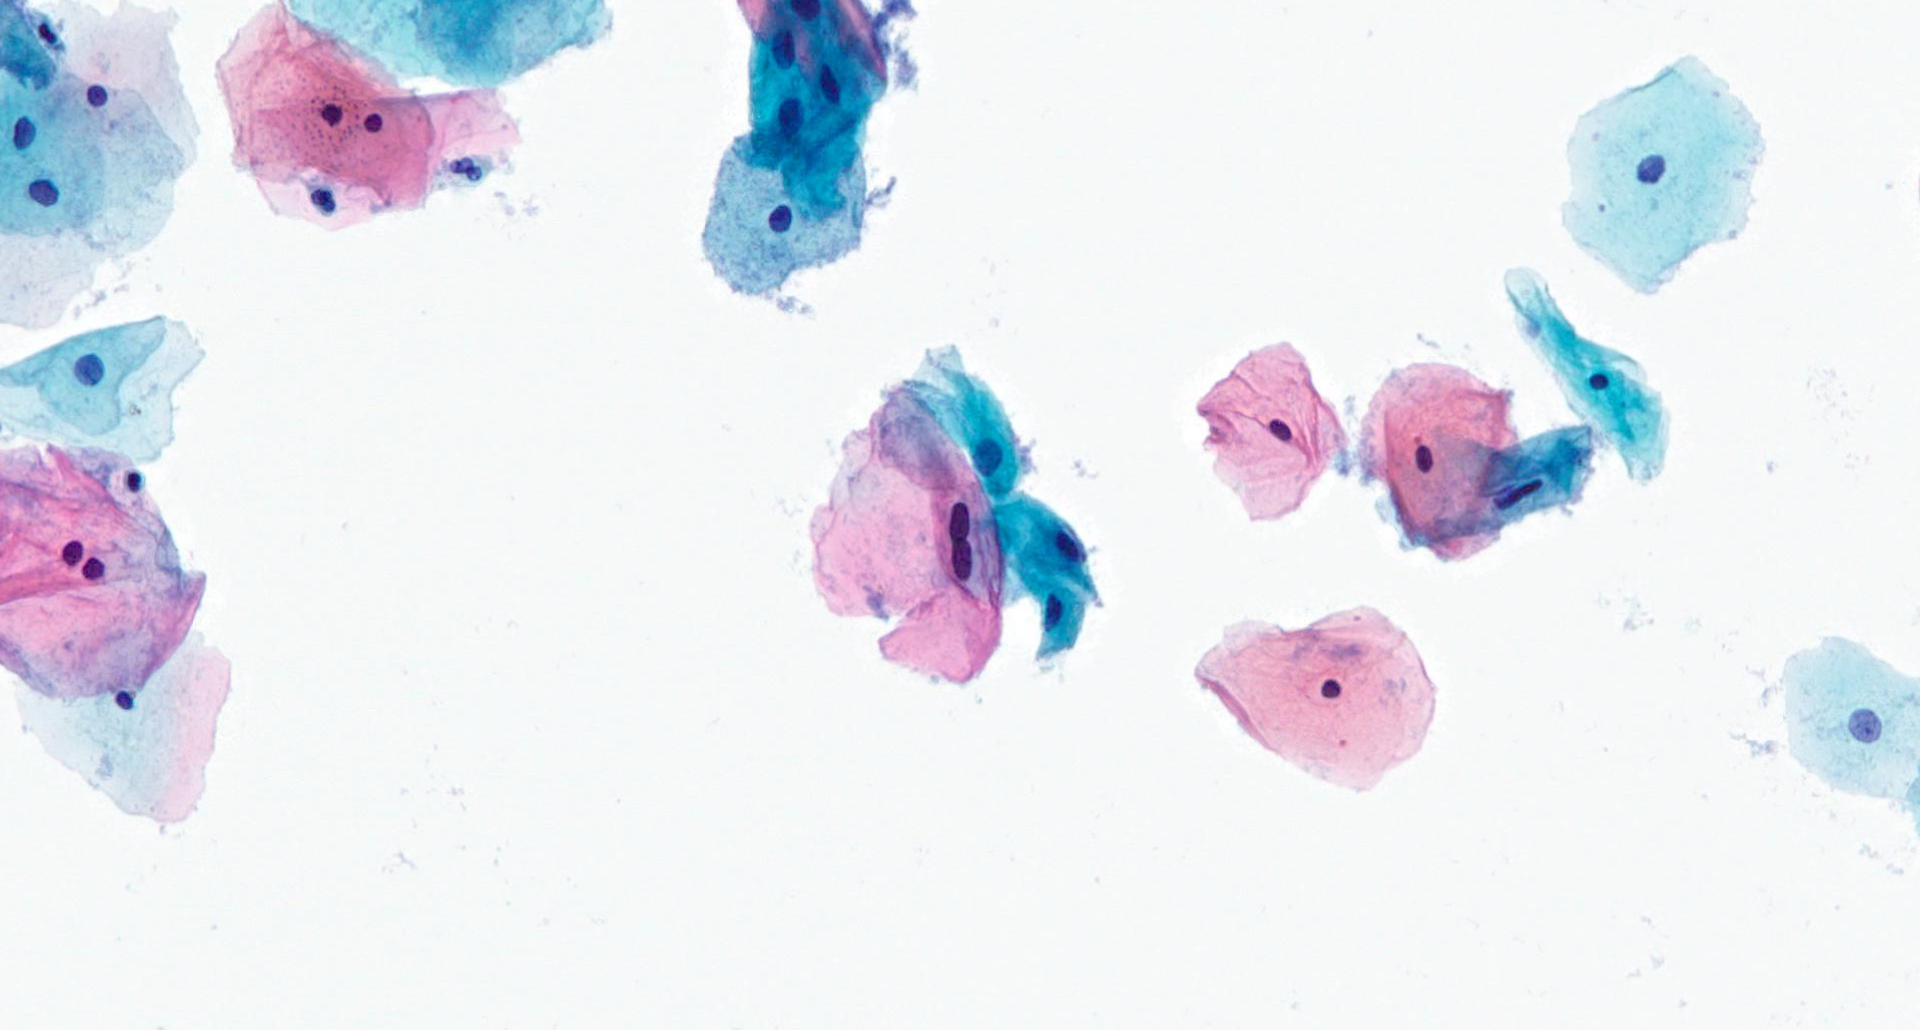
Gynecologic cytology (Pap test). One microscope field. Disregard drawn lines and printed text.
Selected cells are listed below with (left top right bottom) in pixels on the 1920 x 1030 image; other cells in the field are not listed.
- (201 13 528 227): superficial squamous cell(s)
- (681 20 907 306): intermediate squamous cell(s)
- (1178 329 1349 543): superficial squamous cell(s)
- (1180 602 1444 794): superficial squamous cell(s)
- (1358 250 1672 554): superficial squamous cell(s)
- (1548 49 1775 288): intermediate squamous cell(s)